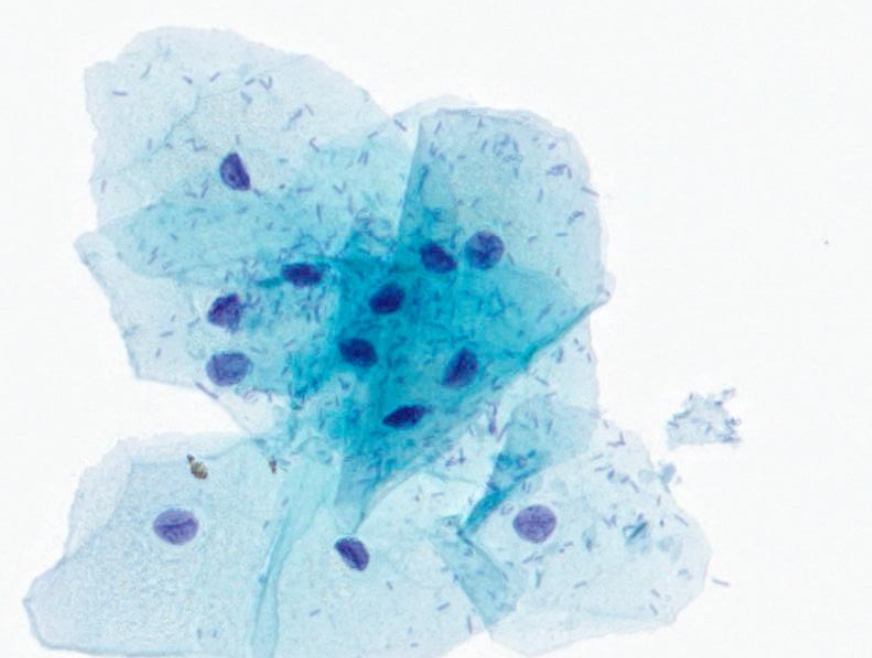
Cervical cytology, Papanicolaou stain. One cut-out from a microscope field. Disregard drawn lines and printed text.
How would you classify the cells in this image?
Intermediate squamous cell(s).